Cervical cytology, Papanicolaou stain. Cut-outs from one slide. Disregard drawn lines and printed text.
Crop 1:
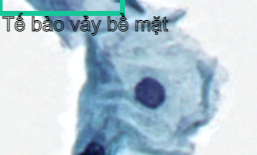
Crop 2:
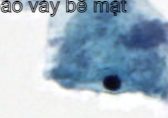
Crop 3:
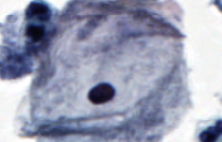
Crop 1: intermediate squamous cell(s)
Crop 2: Gardnerella vaginalis (shift in flora suggestive of bacterial vaginosis)
Crop 3: superficial squamous cell(s)